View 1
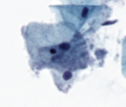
Gynecologic cytology (Pap test).
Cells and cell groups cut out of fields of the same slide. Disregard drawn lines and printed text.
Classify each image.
This shows shift in flora suggestive of bacterial vaginosis.
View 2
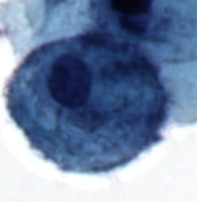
Shift in flora suggestive of bacterial vaginosis.
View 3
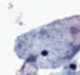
Seen here: shift in flora suggestive of bacterial vaginosis (category: organism).
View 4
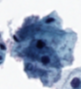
Shift in flora suggestive of bacterial vaginosis.
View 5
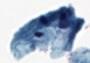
This shows shift in flora suggestive of bacterial vaginosis.
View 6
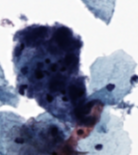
The finding here is shift in flora suggestive of bacterial vaginosis.